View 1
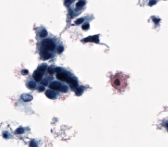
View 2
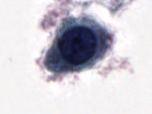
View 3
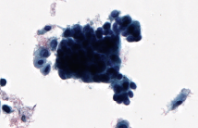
Papanicolaou-stained cervical cytology.
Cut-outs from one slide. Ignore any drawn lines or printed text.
{"view_1": "squamous cell carcinoma", "view_2": "HSIL", "view_3": "ASC-H"}